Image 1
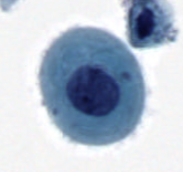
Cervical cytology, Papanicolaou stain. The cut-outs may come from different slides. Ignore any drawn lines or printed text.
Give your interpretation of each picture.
Atypical squamous cells, cannot exclude HSIL (ASC-H). Category: epithelial cell abnormality, squamous.
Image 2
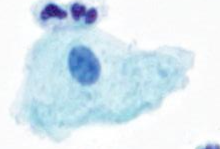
Read as intermediate squamous cell(s).
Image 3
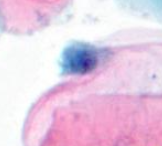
Read as Trichomonas vaginalis.
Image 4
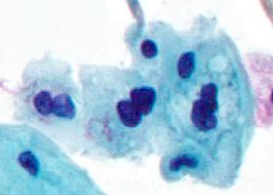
Low-grade squamous intraepithelial lesion (LSIL).
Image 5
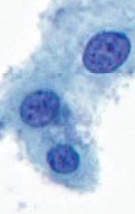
Read as atypical squamous cells, cannot exclude HSIL (ASC-H).
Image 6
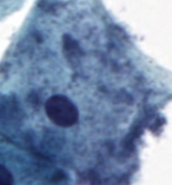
Seen here: Gardnerella vaginalis (category: organism).